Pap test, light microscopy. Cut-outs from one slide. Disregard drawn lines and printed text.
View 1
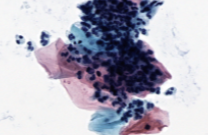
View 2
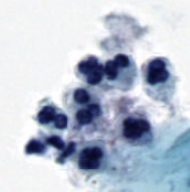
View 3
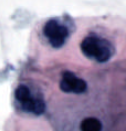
View 1: polymorphonuclear neutrophil(s)
View 2: polymorphonuclear neutrophil(s)
View 3: polymorphonuclear neutrophil(s)